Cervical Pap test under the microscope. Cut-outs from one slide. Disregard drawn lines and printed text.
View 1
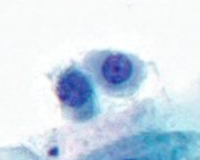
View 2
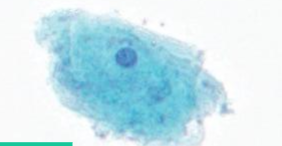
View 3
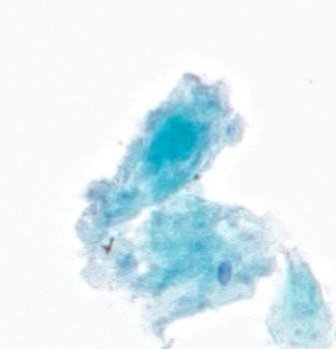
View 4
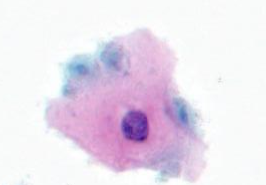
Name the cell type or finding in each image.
View 1: Trichomonas vaginalis
View 2: Trichomonas vaginalis
View 3: Trichomonas vaginalis
View 4: Trichomonas vaginalis